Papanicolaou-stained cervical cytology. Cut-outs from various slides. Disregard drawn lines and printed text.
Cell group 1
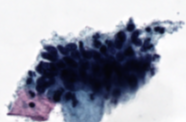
{"finding": "atypical endocervical cells, NOS", "category": "epithelial cell abnormality, glandular"}
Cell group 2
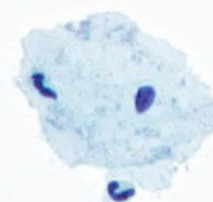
{"finding": "superficial squamous cell(s)", "category": "normal cellular component"}
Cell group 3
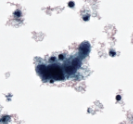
{"finding": "atypical glandular cells, NOS", "category": "epithelial cell abnormality, glandular"}